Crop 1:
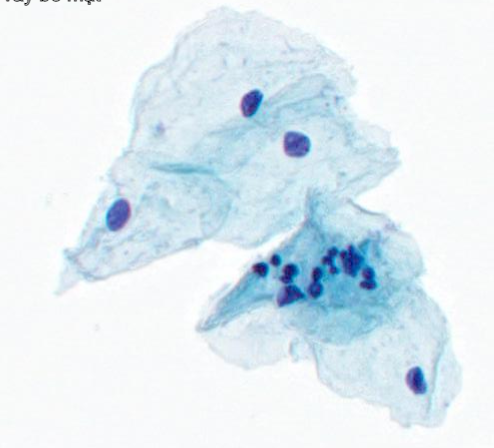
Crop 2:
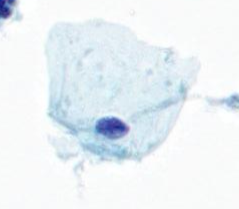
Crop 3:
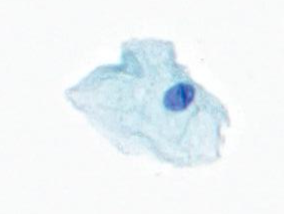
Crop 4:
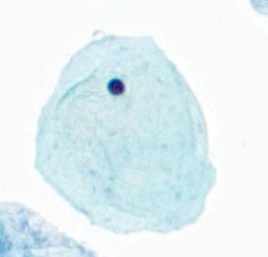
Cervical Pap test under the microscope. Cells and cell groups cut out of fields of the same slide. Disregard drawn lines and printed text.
Crop 1: intermediate squamous cell(s)
Crop 2: intermediate squamous cell(s)
Crop 3: intermediate squamous cell(s)
Crop 4: superficial squamous cell(s)